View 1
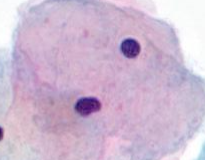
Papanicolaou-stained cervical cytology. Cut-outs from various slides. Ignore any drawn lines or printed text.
Read as superficial squamous cell(s).
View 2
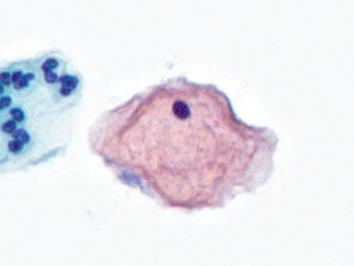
Read as superficial squamous cell(s).